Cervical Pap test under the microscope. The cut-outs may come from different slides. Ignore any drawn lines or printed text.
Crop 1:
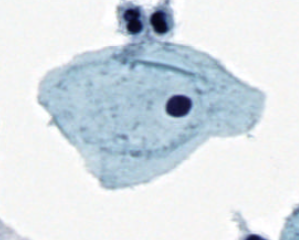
The finding here is Gardnerella vaginalis (shift in flora suggestive of bacterial vaginosis).
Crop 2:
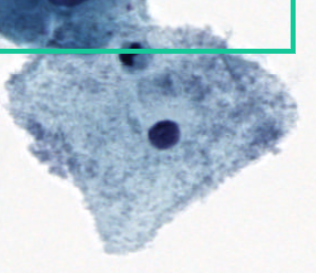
This shows Gardnerella vaginalis (shift in flora suggestive of bacterial vaginosis).